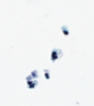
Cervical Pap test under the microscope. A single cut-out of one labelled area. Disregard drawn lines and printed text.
Interpretation: neutrophil(s).